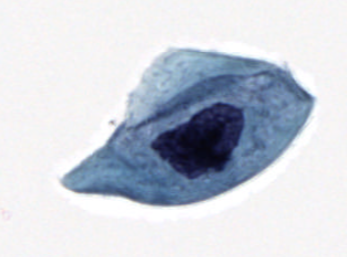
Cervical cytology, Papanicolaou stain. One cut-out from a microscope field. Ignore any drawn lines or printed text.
Read as HSIL.